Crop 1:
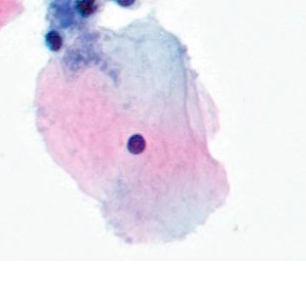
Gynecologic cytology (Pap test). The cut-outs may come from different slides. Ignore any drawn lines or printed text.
The finding here is superficial squamous cell(s).
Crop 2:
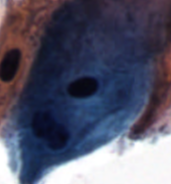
Superficial squamous cell(s).
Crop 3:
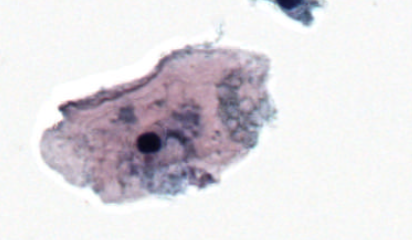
The finding here is superficial squamous cell(s).
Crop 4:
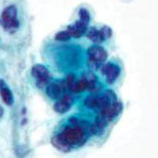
Read as polymorphonuclear neutrophil(s).
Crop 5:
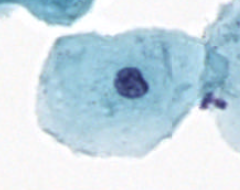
Read as intermediate squamous cell(s).
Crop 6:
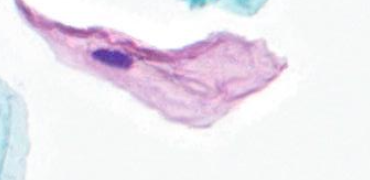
Seen here: superficial squamous cell(s) (category: normal cellular component).
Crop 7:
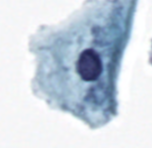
Read as superficial squamous cell(s).
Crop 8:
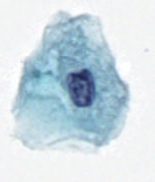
The finding here is intermediate squamous cell(s).